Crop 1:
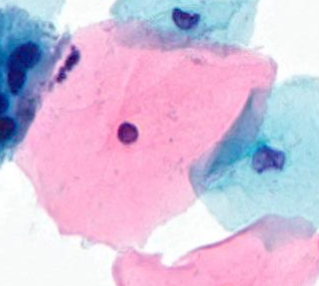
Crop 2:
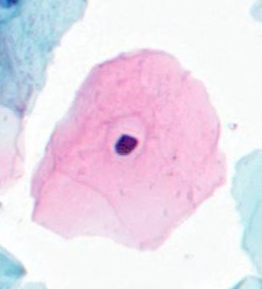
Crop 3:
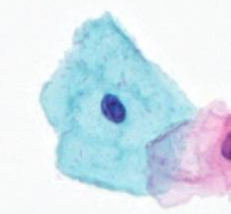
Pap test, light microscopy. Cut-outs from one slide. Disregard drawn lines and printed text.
Crop 1: superficial squamous cell(s)
Crop 2: superficial squamous cell(s)
Crop 3: intermediate squamous cell(s)